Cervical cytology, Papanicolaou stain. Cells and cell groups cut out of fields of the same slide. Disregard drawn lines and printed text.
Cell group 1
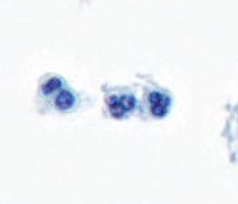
Read as polymorphonuclear neutrophil(s).
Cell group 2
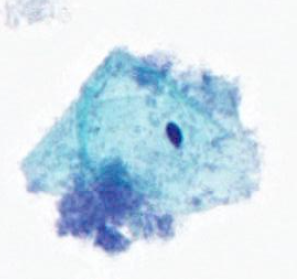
This shows superficial squamous cell(s).
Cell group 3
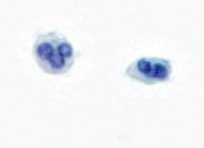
Polymorphonuclear neutrophil(s).
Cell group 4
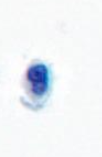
This shows polymorphonuclear neutrophil(s).
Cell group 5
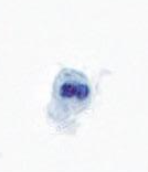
This shows polymorphonuclear neutrophil(s).
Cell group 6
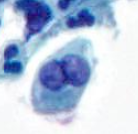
The finding here is cellular changes consistent with herpes simplex virus.
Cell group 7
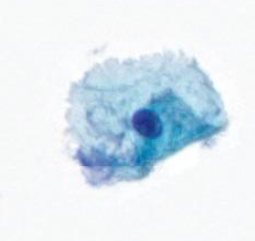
Interpretation: intermediate squamous cell(s).
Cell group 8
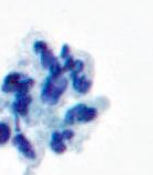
Interpretation: polymorphonuclear neutrophil(s).